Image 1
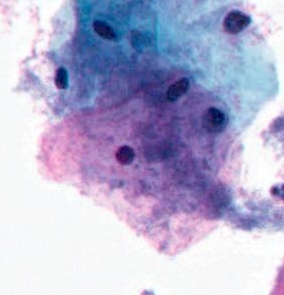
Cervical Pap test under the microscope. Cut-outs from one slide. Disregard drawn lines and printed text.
Seen here: Gardnerella vaginalis (category: organism).
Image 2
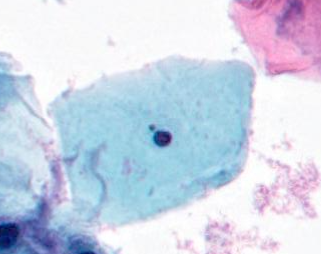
Seen here: superficial squamous cell(s) (category: normal cellular component).
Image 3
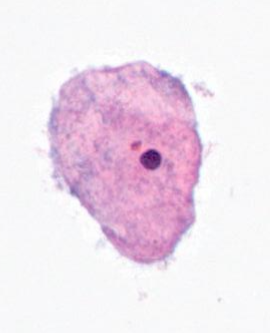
Interpretation: Gardnerella vaginalis.
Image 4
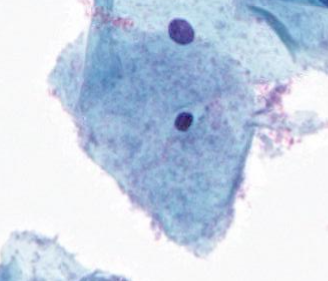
This shows superficial squamous cell(s).